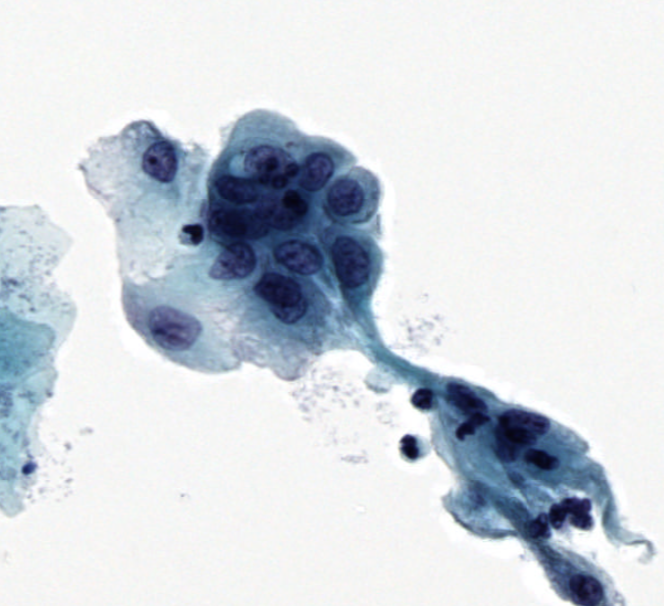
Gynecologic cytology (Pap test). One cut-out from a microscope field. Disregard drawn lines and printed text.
Interpretation: atypical glandular cells, NOS.